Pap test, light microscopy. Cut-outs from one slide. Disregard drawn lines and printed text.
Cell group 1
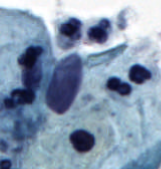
The finding here is LSIL.
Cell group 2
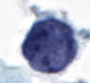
Interpretation: ASC-H.
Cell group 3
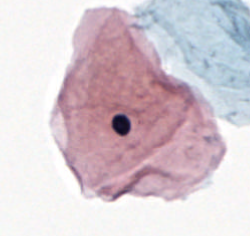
Superficial squamous cell(s). Category: normal cellular component.
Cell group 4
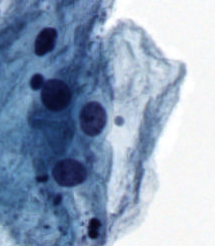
Intermediate squamous cell(s).